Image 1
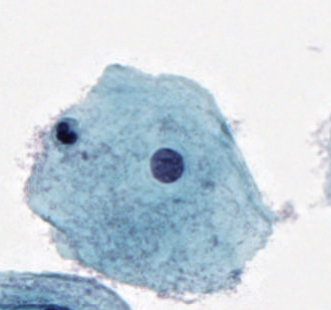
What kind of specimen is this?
Cervical cytology, Papanicolaou stain.
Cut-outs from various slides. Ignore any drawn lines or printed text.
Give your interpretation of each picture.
Seen here: intermediate squamous cell(s) (category: normal cellular component).
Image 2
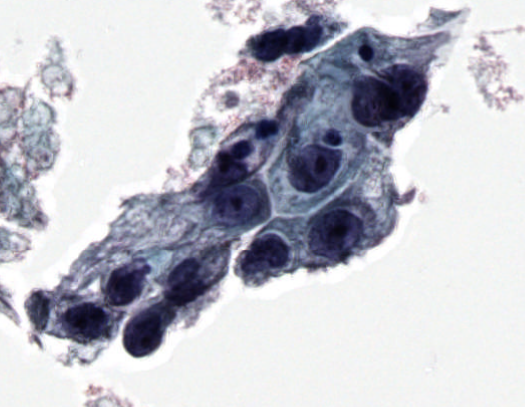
Seen here: high-grade squamous intraepithelial lesion (HSIL) (category: epithelial cell abnormality, squamous).